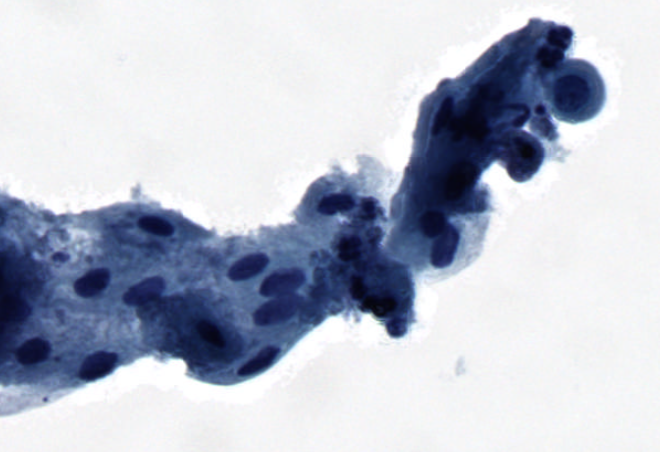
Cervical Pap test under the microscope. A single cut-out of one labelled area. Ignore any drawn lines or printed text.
Read as parabasal cell(s).